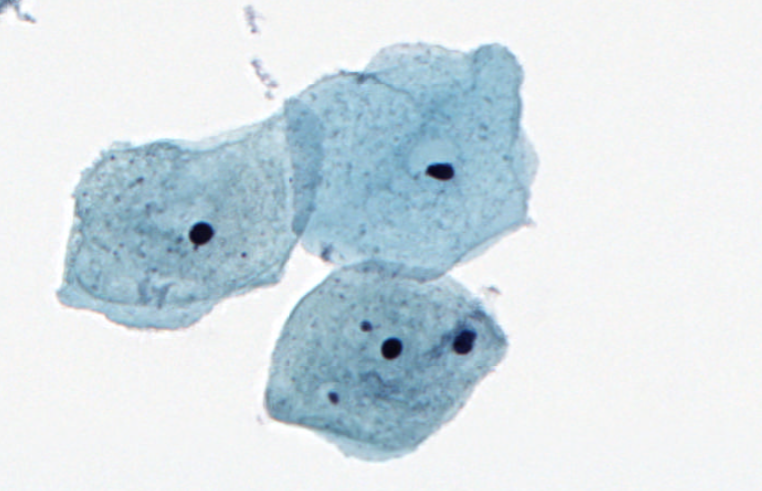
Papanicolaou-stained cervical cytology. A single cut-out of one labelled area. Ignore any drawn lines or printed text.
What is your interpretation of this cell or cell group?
Seen here: superficial squamous cell(s) (category: normal cellular component).